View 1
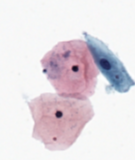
Pap test, light microscopy.
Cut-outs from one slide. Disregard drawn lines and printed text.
Superficial squamous cell(s).
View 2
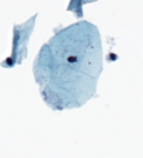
Interpretation: intermediate squamous cell(s).
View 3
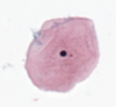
Interpretation: superficial squamous cell(s).
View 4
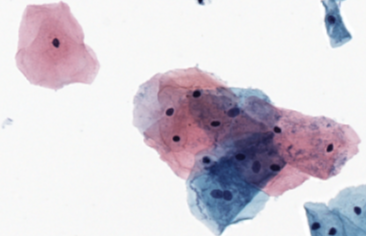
This shows superficial squamous cell(s).
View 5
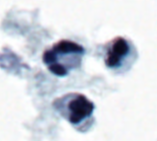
Interpretation: polymorphonuclear neutrophil(s).
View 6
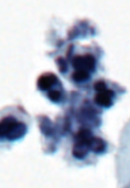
Polymorphonuclear neutrophil(s).